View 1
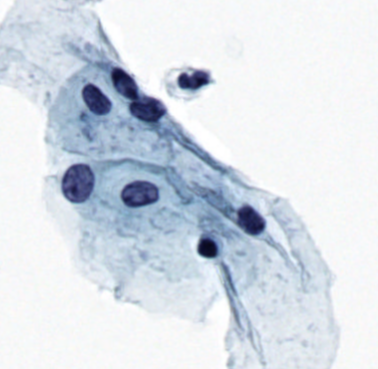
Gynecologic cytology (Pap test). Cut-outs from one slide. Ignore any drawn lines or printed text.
Read as intermediate squamous cell(s).
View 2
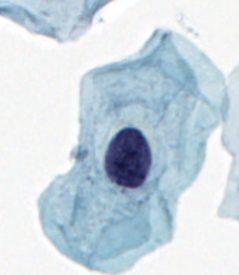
Seen here: ASC-US (category: epithelial cell abnormality, squamous).
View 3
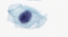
Read as low-grade squamous intraepithelial lesion (LSIL).
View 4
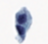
Read as ASC-H.
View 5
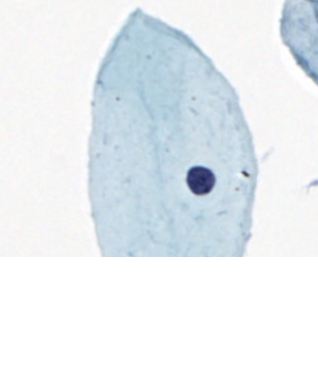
Intermediate squamous cell(s). Category: normal cellular component.
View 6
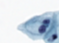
Interpretation: ASC-US.
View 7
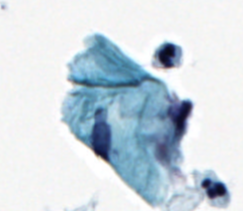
The finding here is intermediate squamous cell(s).
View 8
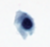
The finding here is ASC-H.